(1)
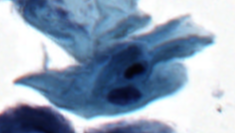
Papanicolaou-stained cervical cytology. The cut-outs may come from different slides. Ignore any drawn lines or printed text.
Finding: intermediate squamous cell(s)
Category: normal cellular component
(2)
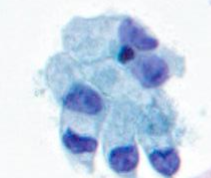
Finding: endocervical glandular cell(s)
Category: normal cellular component
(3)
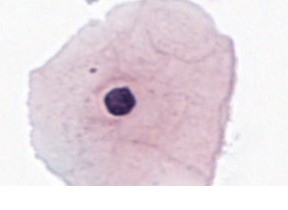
Finding: superficial squamous cell(s)
Category: normal cellular component